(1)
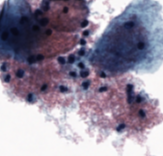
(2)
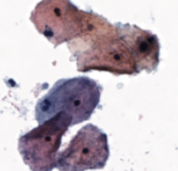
Cervical cytology, Papanicolaou stain.
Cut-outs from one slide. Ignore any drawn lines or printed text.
{"image_1": "Gardnerella vaginalis", "image_2": "Gardnerella vaginalis"}